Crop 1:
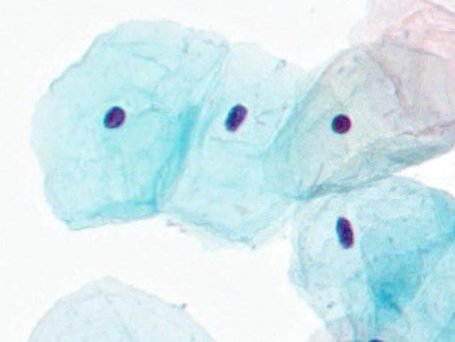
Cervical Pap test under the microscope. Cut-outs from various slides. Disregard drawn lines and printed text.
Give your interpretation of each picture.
Superficial squamous cell(s).
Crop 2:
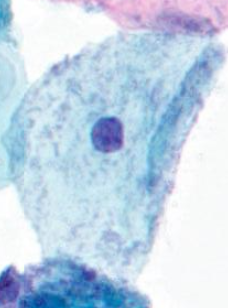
Gardnerella vaginalis.
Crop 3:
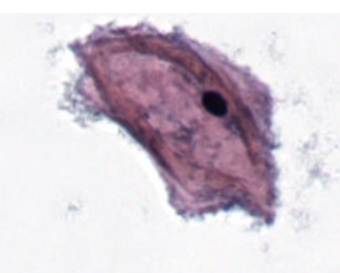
Interpretation: superficial squamous cell(s).
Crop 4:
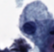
This shows LSIL.
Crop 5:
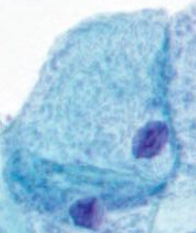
Gardnerella vaginalis.